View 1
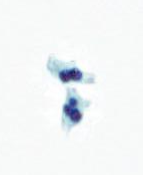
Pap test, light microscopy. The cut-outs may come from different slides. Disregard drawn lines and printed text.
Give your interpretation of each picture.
The finding here is neutrophil(s).
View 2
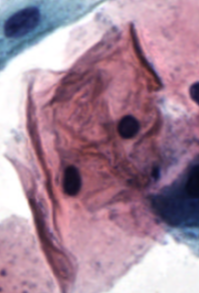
Superficial squamous cell(s).
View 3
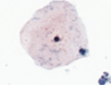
Read as superficial squamous cell(s).
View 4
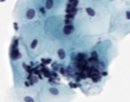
The finding here is Candida spp.
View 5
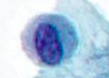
This shows ASC-H.
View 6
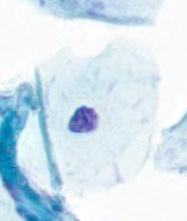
The finding here is ASC-US.